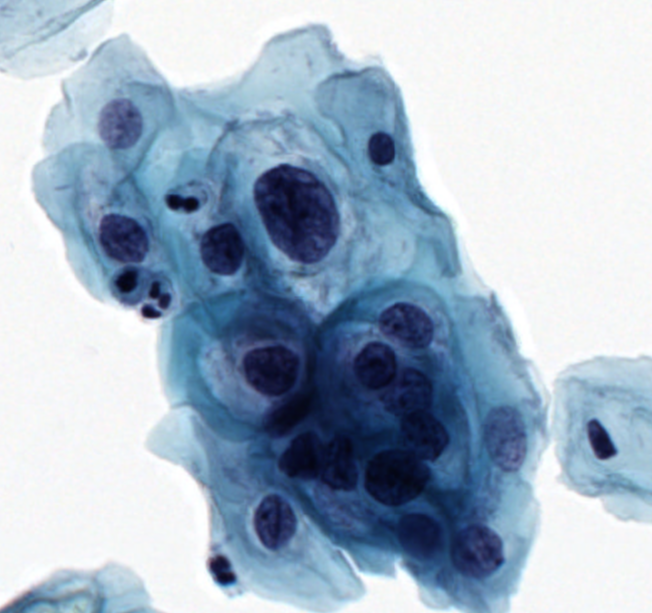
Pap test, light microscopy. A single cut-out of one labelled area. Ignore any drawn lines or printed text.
The finding here is LSIL.